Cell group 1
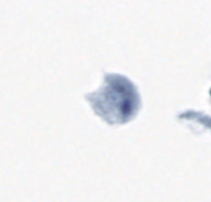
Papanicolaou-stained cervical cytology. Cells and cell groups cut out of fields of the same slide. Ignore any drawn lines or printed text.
Trichomonas vaginalis. Category: organism.
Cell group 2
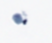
Seen here: Trichomonas vaginalis (category: organism).
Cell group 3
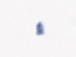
Seen here: Trichomonas vaginalis (category: organism).
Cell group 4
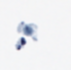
Interpretation: Trichomonas vaginalis.
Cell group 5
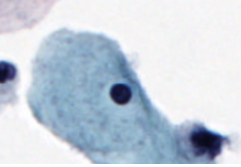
Interpretation: superficial squamous cell(s).
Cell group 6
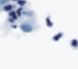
This shows Trichomonas vaginalis.
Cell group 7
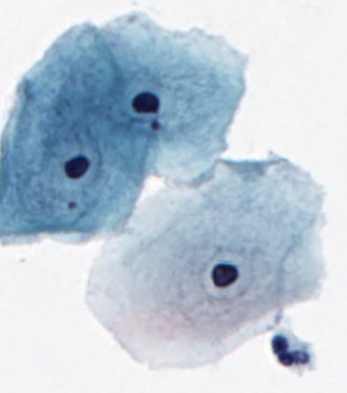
Superficial squamous cell(s). Category: normal cellular component.
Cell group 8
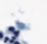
This shows Trichomonas vaginalis.